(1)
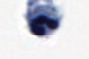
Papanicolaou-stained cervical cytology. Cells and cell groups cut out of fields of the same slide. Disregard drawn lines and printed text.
{"finding": "neutrophil(s)"}
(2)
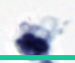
{"finding": "neutrophil(s)"}
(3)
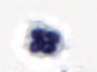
{"finding": "neutrophil(s)"}
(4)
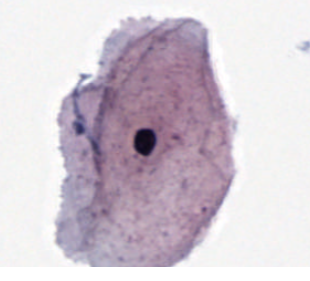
{"finding": "superficial squamous cell(s)", "category": "normal cellular component"}
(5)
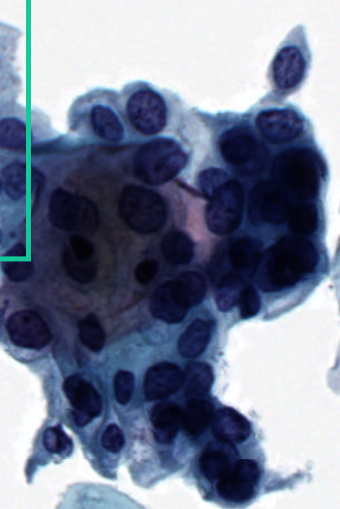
{"finding": "HSIL", "category": "epithelial cell abnormality, squamous"}